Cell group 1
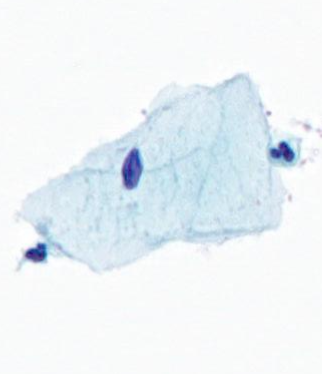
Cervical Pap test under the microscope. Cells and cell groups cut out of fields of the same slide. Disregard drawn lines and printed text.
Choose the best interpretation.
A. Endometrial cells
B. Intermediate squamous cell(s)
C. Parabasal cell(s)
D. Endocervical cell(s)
B. Intermediate squamous cell(s)
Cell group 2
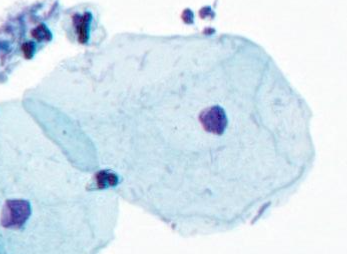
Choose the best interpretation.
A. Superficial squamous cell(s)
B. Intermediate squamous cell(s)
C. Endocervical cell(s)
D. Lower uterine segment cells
B. Intermediate squamous cell(s)